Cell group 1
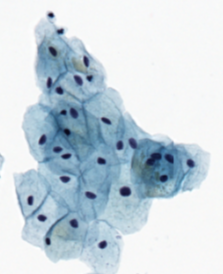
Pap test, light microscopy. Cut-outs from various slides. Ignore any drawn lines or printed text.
Intermediate squamous cell(s). Category: normal cellular component.
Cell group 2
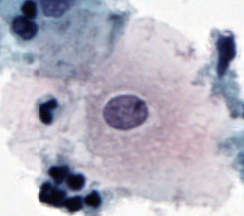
Seen here: intermediate squamous cell(s) (category: normal cellular component).
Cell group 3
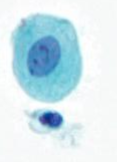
This shows squamous metaplasia.
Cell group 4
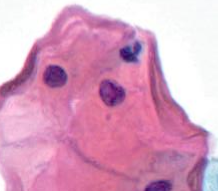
This shows superficial squamous cell(s).
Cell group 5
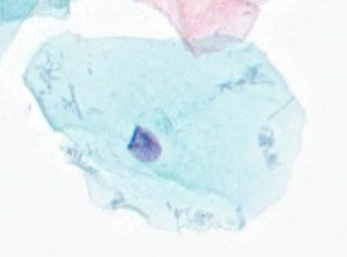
Intermediate squamous cell(s).